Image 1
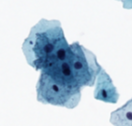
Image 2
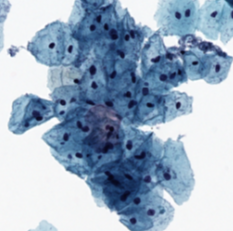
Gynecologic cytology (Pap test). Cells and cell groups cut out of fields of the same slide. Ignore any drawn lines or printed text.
Image 1: intermediate squamous cell(s)
Image 2: intermediate squamous cell(s)